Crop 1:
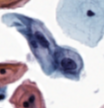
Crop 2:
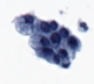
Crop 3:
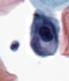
Cervical cytology, Papanicolaou stain.
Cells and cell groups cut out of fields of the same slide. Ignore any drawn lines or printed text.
Crop 1: low-grade squamous intraepithelial lesion (LSIL)
Crop 2: endocervical cell(s)
Crop 3: low-grade squamous intraepithelial lesion (LSIL)